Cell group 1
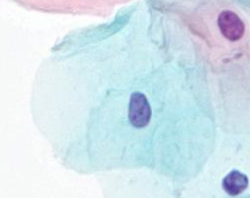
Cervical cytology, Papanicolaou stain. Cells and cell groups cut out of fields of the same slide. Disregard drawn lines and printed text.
The finding here is intermediate squamous cell(s).
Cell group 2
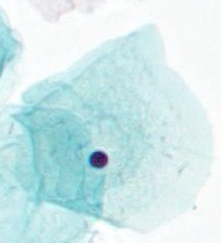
Superficial squamous cell(s). Category: normal cellular component.
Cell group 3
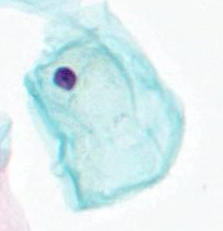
Interpretation: superficial squamous cell(s).